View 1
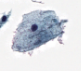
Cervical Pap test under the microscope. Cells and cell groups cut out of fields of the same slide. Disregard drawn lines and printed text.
Finding: shift in flora suggestive of bacterial vaginosis
Category: organism
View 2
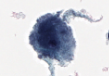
Finding: shift in flora suggestive of bacterial vaginosis
Category: organism
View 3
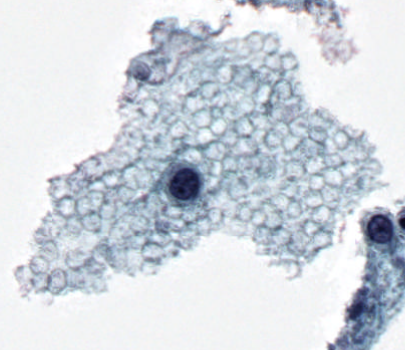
Finding: superficial squamous cell(s)
Category: normal cellular component
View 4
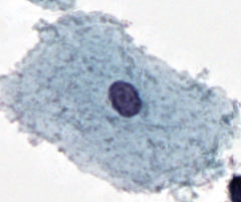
Finding: intermediate squamous cell(s)
Category: normal cellular component
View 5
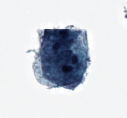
Finding: shift in flora suggestive of bacterial vaginosis
Category: organism